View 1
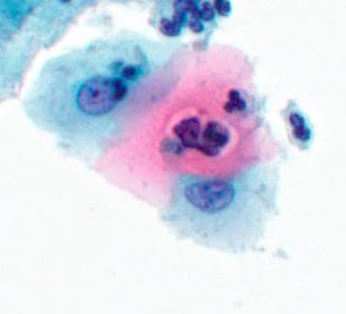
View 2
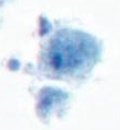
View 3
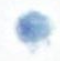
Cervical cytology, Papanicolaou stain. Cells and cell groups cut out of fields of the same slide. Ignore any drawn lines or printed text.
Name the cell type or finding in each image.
View 1: squamous cell(s) with repair
View 2: Trichomonas vaginalis
View 3: Trichomonas vaginalis